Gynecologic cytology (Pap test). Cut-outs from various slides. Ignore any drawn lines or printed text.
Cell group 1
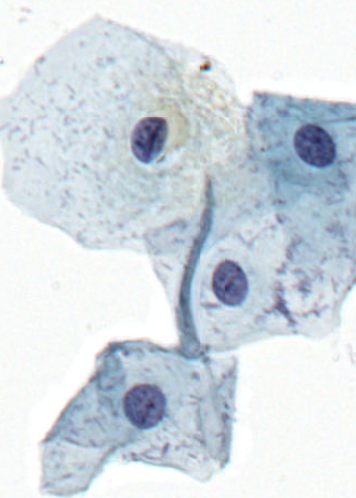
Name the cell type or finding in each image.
Interpretation: intermediate squamous cell(s).
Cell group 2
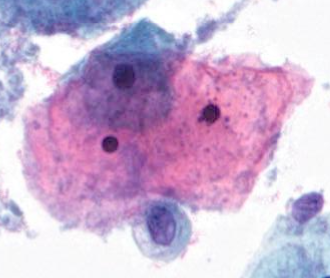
Superficial squamous cell(s).
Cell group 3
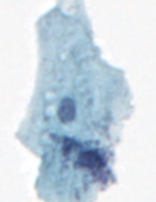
Read as intermediate squamous cell(s).
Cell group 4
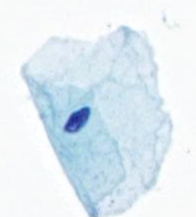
Superficial squamous cell(s). Category: normal cellular component.
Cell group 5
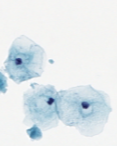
The finding here is superficial squamous cell(s).
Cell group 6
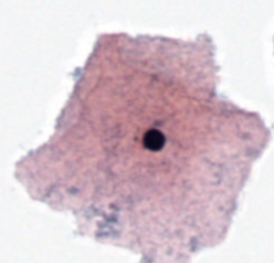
Seen here: superficial squamous cell(s) (category: normal cellular component).
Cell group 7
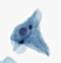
Interpretation: squamous metaplasia.
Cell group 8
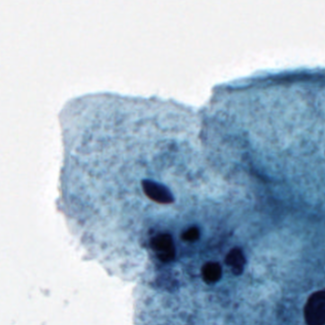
Interpretation: superficial squamous cell(s).